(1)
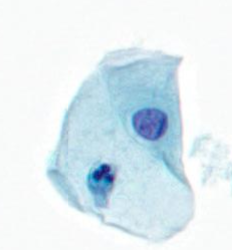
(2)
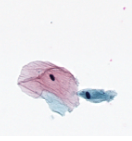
Cervical cytology, Papanicolaou stain.
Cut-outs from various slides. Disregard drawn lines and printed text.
Image 1: intermediate squamous cell(s)
Image 2: superficial squamous cell(s)